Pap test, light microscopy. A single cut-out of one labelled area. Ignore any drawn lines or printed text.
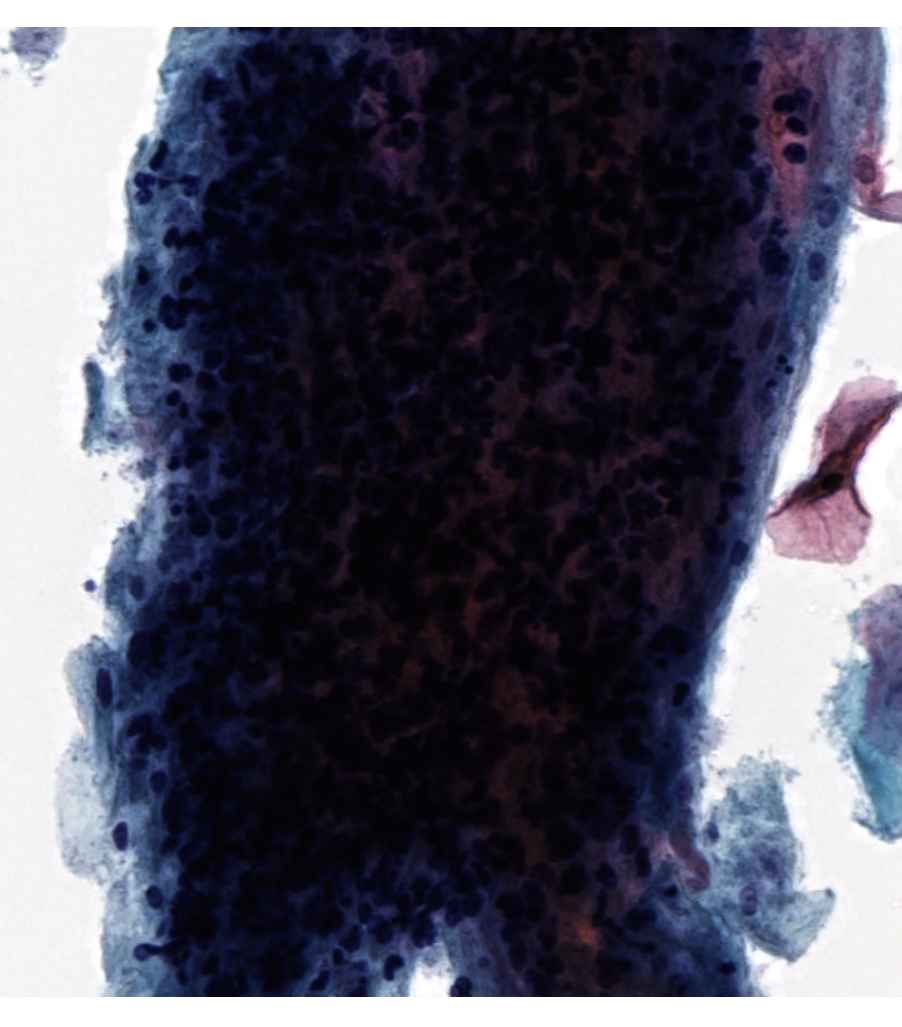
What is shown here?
This shows neutrophil(s).